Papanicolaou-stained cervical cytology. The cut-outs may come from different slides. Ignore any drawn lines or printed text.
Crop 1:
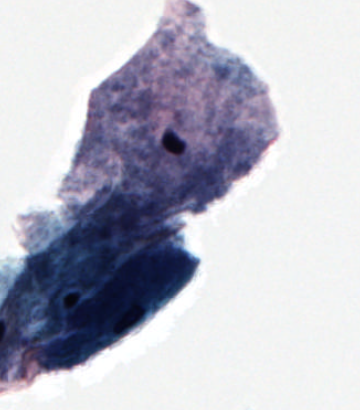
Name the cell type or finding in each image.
Gardnerella vaginalis.
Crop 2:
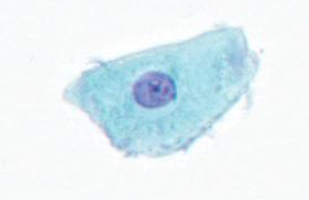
Read as intermediate squamous cell(s).
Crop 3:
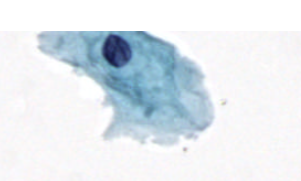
Seen here: intermediate squamous cell(s) (category: normal cellular component).
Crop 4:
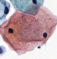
Superficial squamous cell(s).